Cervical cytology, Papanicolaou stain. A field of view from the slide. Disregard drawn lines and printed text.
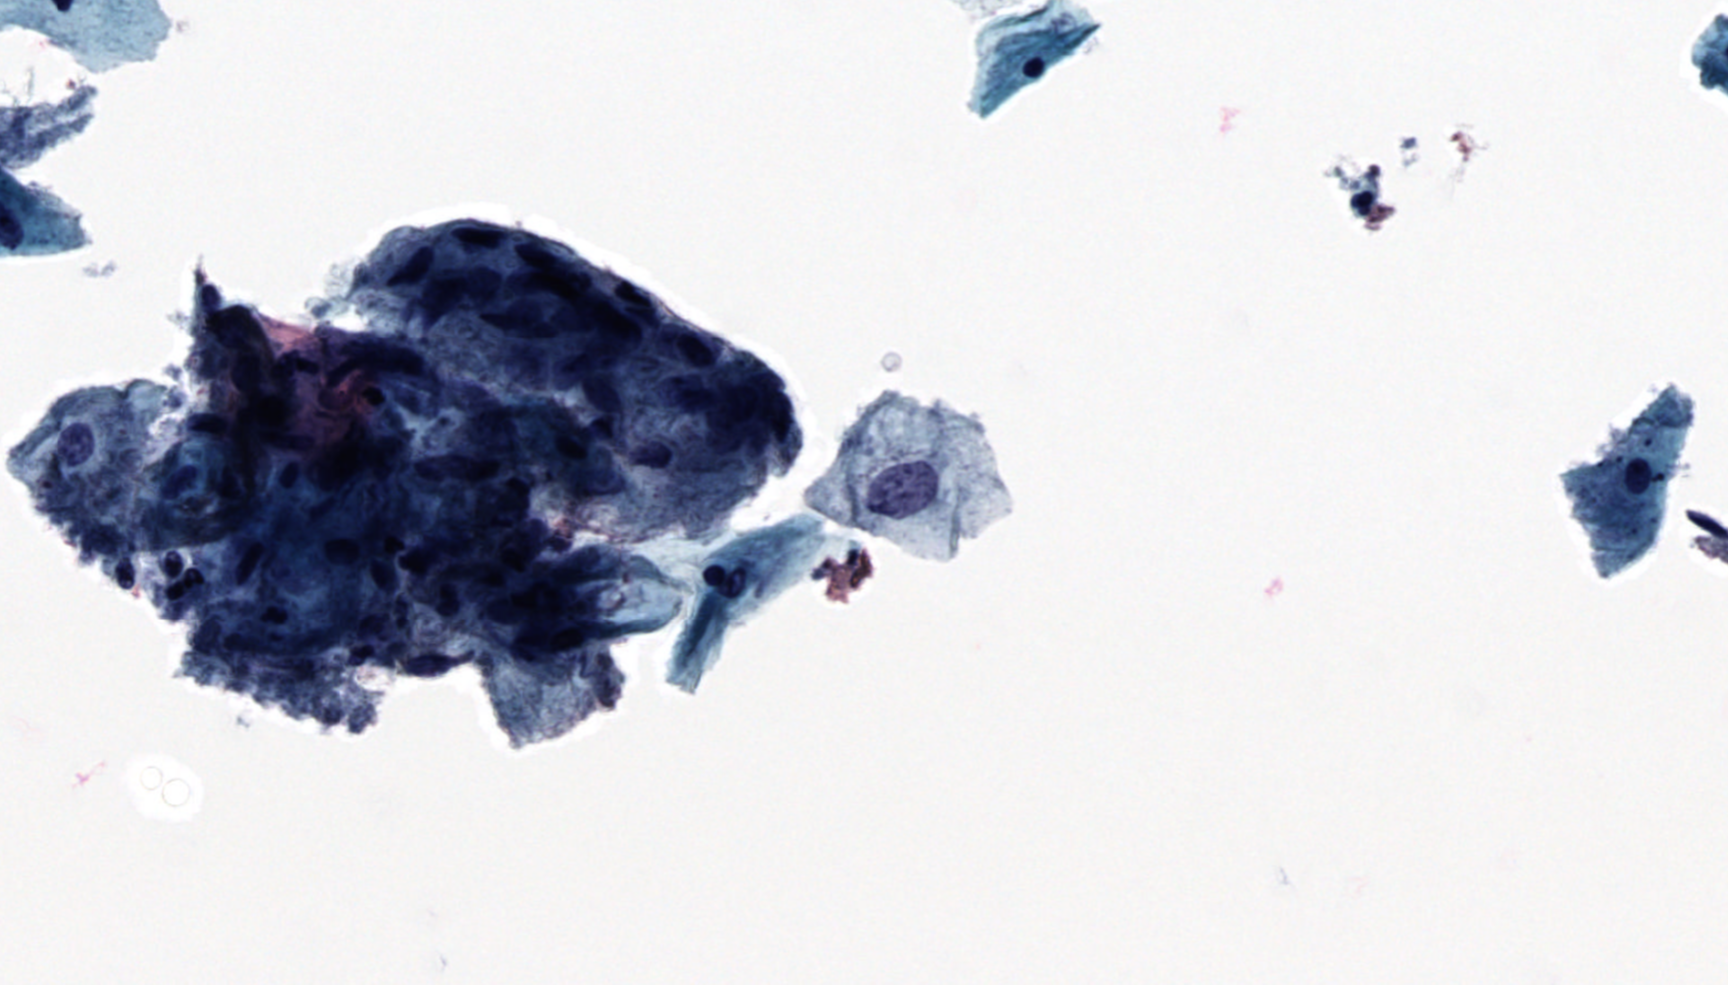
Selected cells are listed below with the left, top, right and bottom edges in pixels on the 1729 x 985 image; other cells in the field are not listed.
- left=323, top=164, right=804, bottom=518: endocervical cell(s)
- left=774, top=349, right=1044, bottom=597: ASC-US